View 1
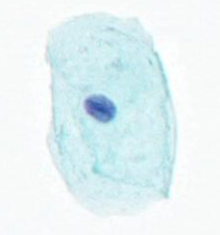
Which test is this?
Papanicolaou-stained cervical cytology.
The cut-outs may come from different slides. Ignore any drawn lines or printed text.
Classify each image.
Seen here: intermediate squamous cell(s) (category: normal cellular component).
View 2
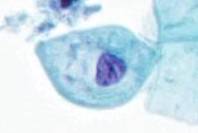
ASC-H. Category: epithelial cell abnormality, squamous.
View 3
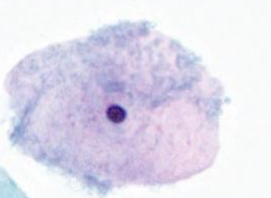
Superficial squamous cell(s).
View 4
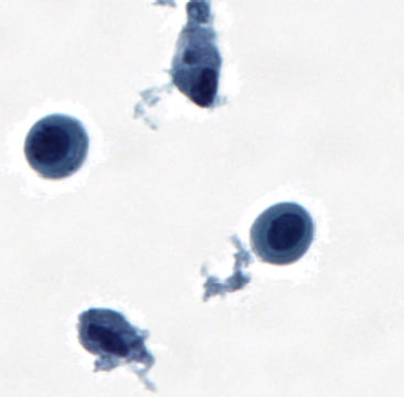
Interpretation: parabasal cell(s).
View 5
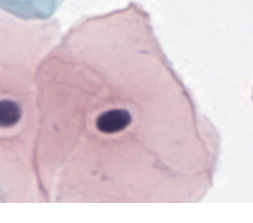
Read as superficial squamous cell(s).
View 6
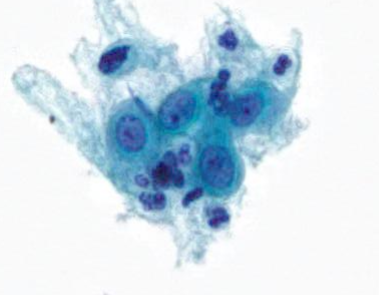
Read as squamous metaplasia.